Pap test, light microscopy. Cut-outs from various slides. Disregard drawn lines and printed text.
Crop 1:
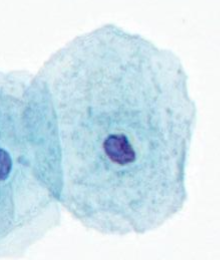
Seen here: intermediate squamous cell(s) (category: normal cellular component).
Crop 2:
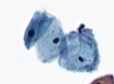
The finding here is superficial squamous cell(s).
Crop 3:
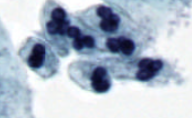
Neutrophil(s).
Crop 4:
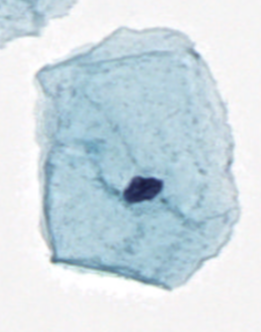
This shows intermediate squamous cell(s).
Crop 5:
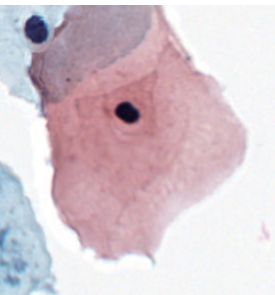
Seen here: superficial squamous cell(s) (category: normal cellular component).
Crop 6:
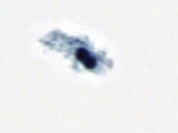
Read as neutrophil(s).